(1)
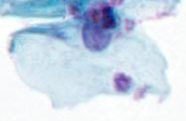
Cervical cytology, Papanicolaou stain.
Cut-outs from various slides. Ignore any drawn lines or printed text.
{"finding": "intermediate squamous cell(s)", "category": "normal cellular component"}
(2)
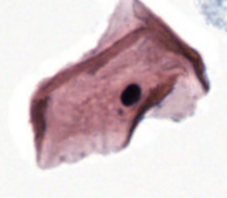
{"finding": "superficial squamous cell(s)", "category": "normal cellular component"}
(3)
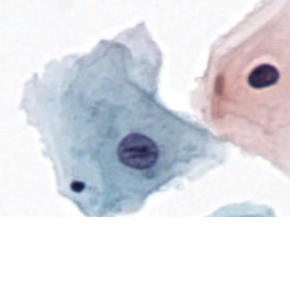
{"finding": "intermediate squamous cell(s)", "category": "normal cellular component"}
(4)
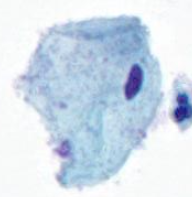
{"finding": "superficial squamous cell(s)", "category": "normal cellular component"}
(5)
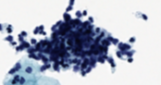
{"finding": "neutrophil(s)"}
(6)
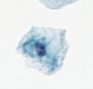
{"finding": "intermediate squamous cell(s)", "category": "normal cellular component"}